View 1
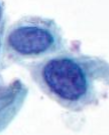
Gynecologic cytology (Pap test).
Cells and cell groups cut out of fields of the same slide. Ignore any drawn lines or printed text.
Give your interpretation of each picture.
High-grade squamous intraepithelial lesion (HSIL).
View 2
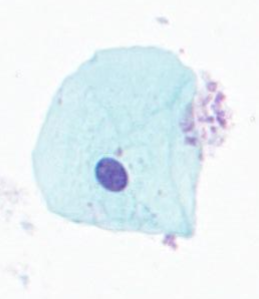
Intermediate squamous cell(s).
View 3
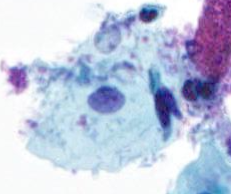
Seen here: intermediate squamous cell(s) (category: normal cellular component).
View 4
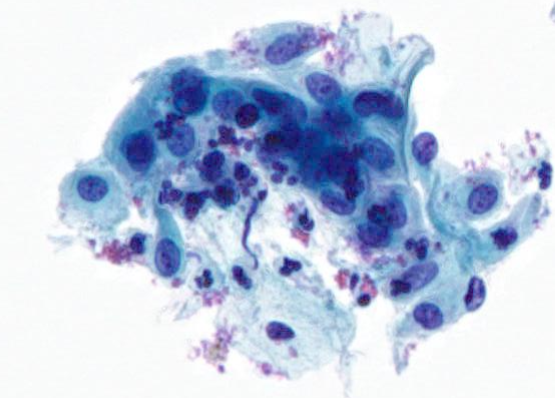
This shows squamous metaplasia.